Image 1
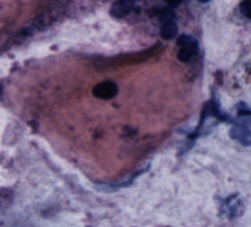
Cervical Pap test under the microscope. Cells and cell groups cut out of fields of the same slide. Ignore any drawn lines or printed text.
Interpretation: superficial squamous cell(s).
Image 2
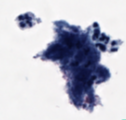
The finding here is bacteria morphologically consistent with Actinomyces spp.
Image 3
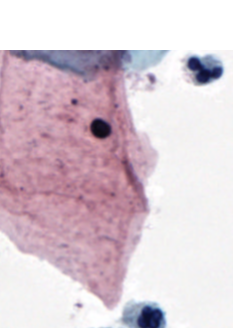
Superficial squamous cell(s). Category: normal cellular component.
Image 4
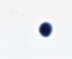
Seen here: atypical squamous cells, cannot exclude HSIL (ASC-H) (category: epithelial cell abnormality, squamous).
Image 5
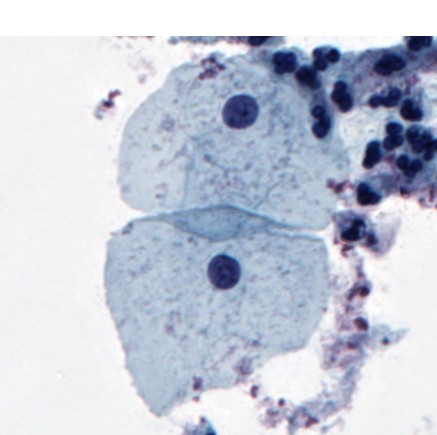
Seen here: intermediate squamous cell(s) (category: normal cellular component).
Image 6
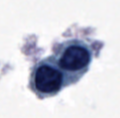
Read as atypical squamous cells, cannot exclude HSIL (ASC-H).